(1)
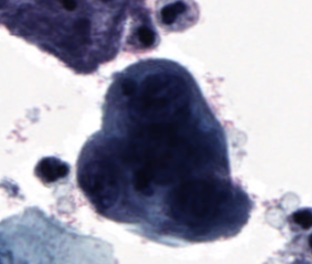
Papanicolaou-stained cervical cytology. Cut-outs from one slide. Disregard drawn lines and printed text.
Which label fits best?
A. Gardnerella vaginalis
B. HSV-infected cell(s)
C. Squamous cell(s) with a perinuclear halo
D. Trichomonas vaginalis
B. HSV-infected cell(s)
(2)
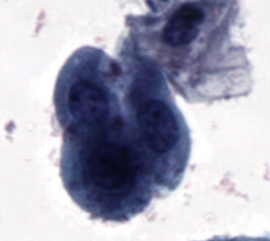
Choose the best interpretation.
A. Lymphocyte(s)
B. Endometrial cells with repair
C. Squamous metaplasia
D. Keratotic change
C. Squamous metaplasia
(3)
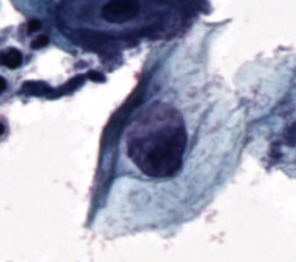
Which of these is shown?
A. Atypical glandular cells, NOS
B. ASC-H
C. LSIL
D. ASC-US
D. ASC-US